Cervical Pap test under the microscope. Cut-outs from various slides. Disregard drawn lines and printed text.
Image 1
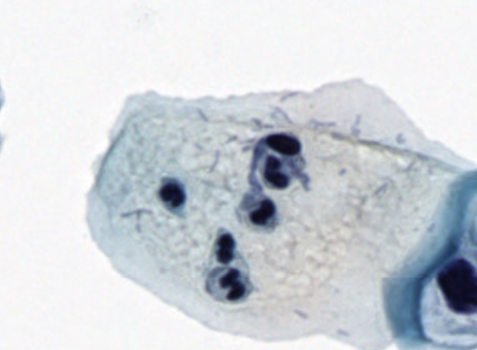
Superficial squamous cell(s). Category: normal cellular component.
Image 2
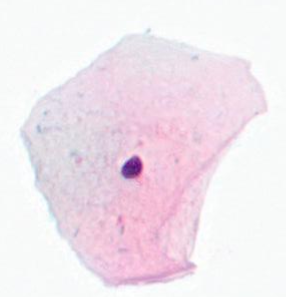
Interpretation: superficial squamous cell(s).
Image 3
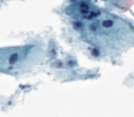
Trichomonas vaginalis.
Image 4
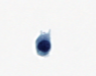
Interpretation: atypical squamous cells, cannot exclude HSIL (ASC-H).